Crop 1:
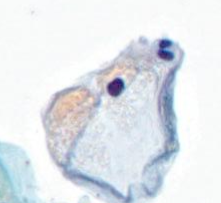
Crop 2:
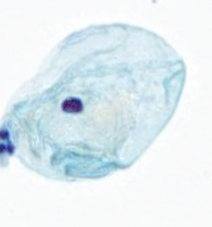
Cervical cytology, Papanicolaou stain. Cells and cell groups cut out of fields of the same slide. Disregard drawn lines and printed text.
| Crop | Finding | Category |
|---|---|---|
| 1 | superficial squamous cell(s) | normal cellular component |
| 2 | superficial squamous cell(s) | normal cellular component |